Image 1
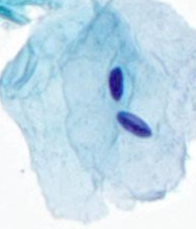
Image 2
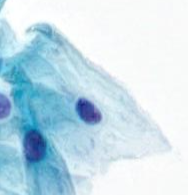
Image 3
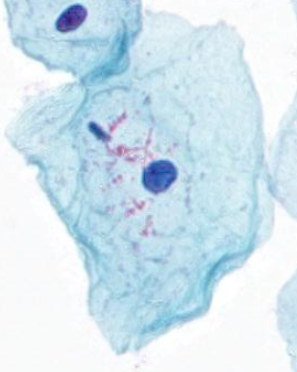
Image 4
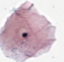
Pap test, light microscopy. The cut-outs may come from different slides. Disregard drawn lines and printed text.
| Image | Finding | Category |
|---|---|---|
| 1 | superficial squamous cell(s) | normal cellular component |
| 2 | intermediate squamous cell(s) | normal cellular component |
| 3 | intermediate squamous cell(s) | normal cellular component |
| 4 | superficial squamous cell(s) | normal cellular component |